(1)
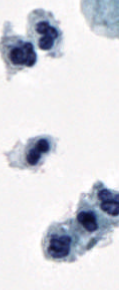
Pap test, light microscopy.
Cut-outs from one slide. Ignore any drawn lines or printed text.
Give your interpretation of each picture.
Interpretation: neutrophil(s).
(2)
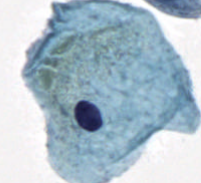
Interpretation: intermediate squamous cell(s).
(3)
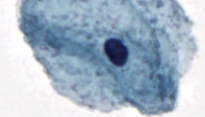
Intermediate squamous cell(s). Category: normal cellular component.
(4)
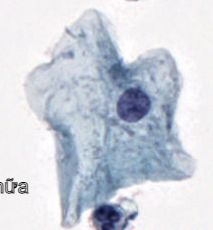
Interpretation: intermediate squamous cell(s).